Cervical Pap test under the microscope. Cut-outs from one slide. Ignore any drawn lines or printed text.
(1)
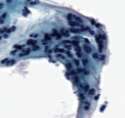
The finding here is polymorphonuclear neutrophil(s).
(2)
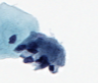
The finding here is endocervical cell(s).
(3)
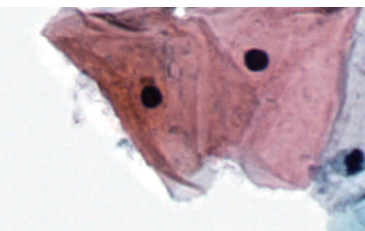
This shows superficial squamous cell(s).
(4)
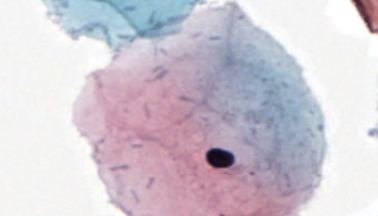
Read as superficial squamous cell(s).
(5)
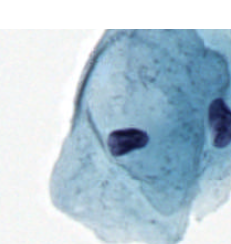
Intermediate squamous cell(s).
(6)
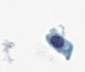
Interpretation: squamous metaplasia.